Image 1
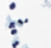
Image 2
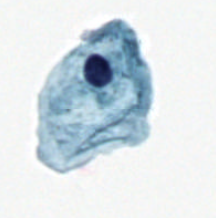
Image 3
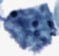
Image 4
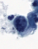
Cervical cytology, Papanicolaou stain.
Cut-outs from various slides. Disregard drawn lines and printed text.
{"image_1": "neutrophil(s)", "image_2": "intermediate squamous cell(s)", "image_3": "Gardnerella vaginalis", "image_4": "HSIL"}